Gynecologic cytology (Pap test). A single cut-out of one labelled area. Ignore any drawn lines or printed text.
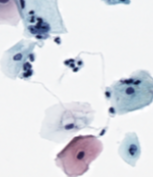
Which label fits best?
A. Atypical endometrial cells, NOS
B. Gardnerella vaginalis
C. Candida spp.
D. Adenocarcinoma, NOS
C. Candida spp.